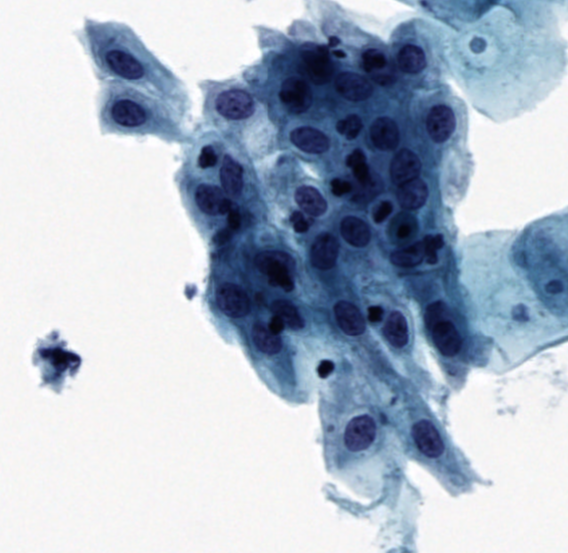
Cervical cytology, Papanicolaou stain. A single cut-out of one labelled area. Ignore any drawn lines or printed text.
Finding: squamous metaplasia
Category: non-neoplastic finding